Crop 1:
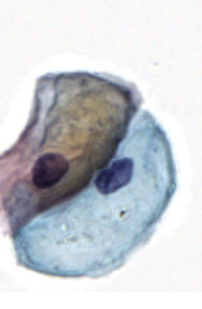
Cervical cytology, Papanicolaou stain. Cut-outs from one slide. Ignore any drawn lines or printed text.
ASC-US.
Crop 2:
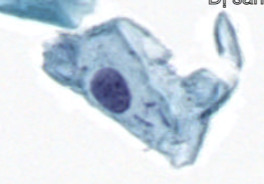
Read as ASC-US.
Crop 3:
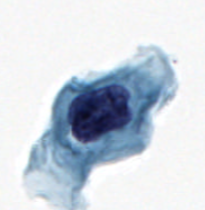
The finding here is low-grade squamous intraepithelial lesion (LSIL).
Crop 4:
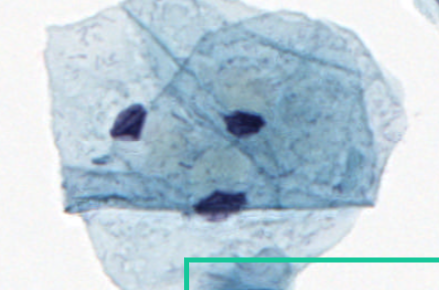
The finding here is intermediate squamous cell(s).